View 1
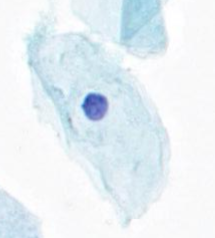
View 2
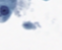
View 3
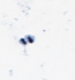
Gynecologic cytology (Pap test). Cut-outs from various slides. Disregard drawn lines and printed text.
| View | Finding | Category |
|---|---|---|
| 1 | intermediate squamous cell(s) | normal cellular component |
| 2 | Trichomonas vaginalis | organism |
| 3 | neutrophil(s) | - |